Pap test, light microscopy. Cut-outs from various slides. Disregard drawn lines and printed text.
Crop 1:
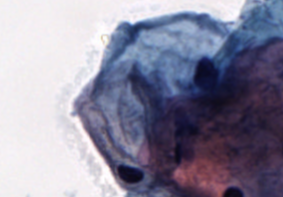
The finding here is intermediate squamous cell(s).
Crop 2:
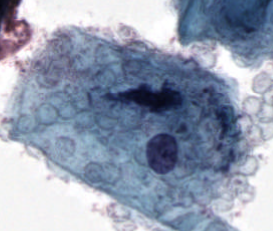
Read as intermediate squamous cell(s).
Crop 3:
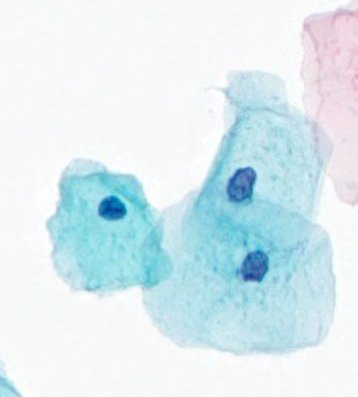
Intermediate squamous cell(s). Category: normal cellular component.
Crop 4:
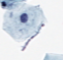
Seen here: fungal organisms morphologically consistent with Candida spp. (category: organism).